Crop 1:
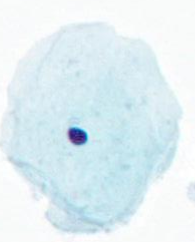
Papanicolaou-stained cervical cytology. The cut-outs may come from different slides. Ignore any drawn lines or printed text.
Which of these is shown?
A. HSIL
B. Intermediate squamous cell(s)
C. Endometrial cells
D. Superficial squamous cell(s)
B. Intermediate squamous cell(s)
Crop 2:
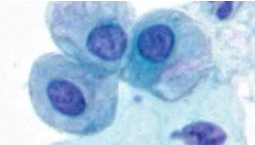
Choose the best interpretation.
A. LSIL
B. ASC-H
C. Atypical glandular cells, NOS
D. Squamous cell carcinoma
B. ASC-H